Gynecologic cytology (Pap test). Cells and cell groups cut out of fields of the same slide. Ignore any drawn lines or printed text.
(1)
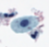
{"finding": "parabasal cell(s)", "category": "normal cellular component"}
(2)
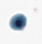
{"finding": "basal cell(s)", "category": "normal cellular component"}
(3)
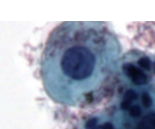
{"finding": "parabasal cell(s)", "category": "normal cellular component"}
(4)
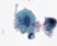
{"finding": "parabasal cell(s)", "category": "normal cellular component"}
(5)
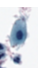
{"finding": "parabasal cell(s)", "category": "normal cellular component"}
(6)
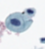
{"finding": "parabasal cell(s)", "category": "normal cellular component"}